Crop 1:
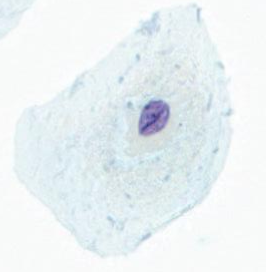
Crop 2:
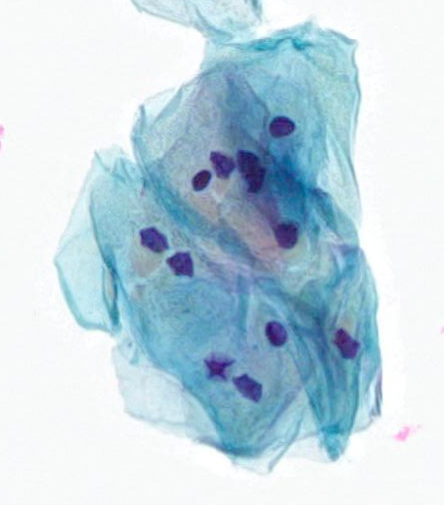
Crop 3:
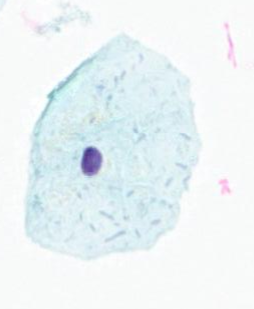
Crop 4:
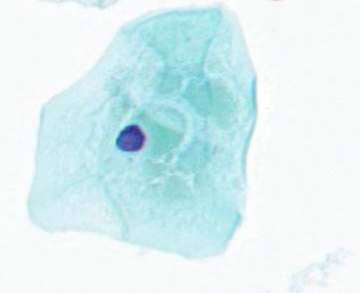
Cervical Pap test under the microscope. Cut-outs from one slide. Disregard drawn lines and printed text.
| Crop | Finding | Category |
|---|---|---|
| 1 | intermediate squamous cell(s) | normal cellular component |
| 2 | intermediate squamous cell(s) | normal cellular component |
| 3 | superficial squamous cell(s) | normal cellular component |
| 4 | superficial squamous cell(s) | normal cellular component |